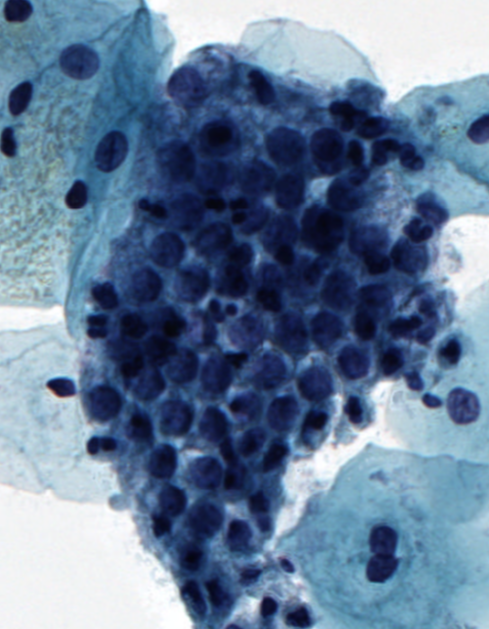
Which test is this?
Cervical cytology, Papanicolaou stain.
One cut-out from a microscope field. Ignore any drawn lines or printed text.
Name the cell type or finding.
Seen here: endocervical cell(s) (category: normal cellular component).